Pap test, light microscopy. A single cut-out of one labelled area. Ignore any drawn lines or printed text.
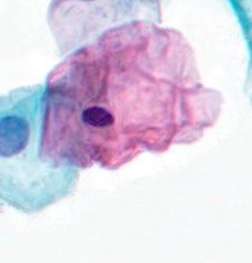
{"finding": "ASC-US", "category": "epithelial cell abnormality, squamous"}